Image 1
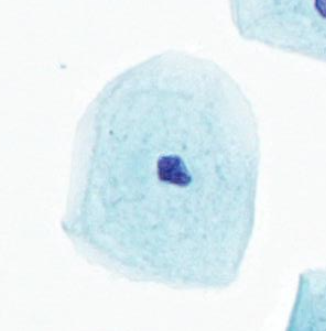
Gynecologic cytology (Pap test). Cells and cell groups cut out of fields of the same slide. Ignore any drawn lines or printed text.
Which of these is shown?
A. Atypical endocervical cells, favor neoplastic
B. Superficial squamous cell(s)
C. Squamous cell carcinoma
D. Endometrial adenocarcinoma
B. Superficial squamous cell(s)
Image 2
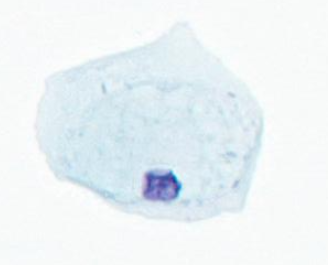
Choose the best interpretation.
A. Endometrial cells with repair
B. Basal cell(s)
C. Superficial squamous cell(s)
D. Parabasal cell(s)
C. Superficial squamous cell(s)